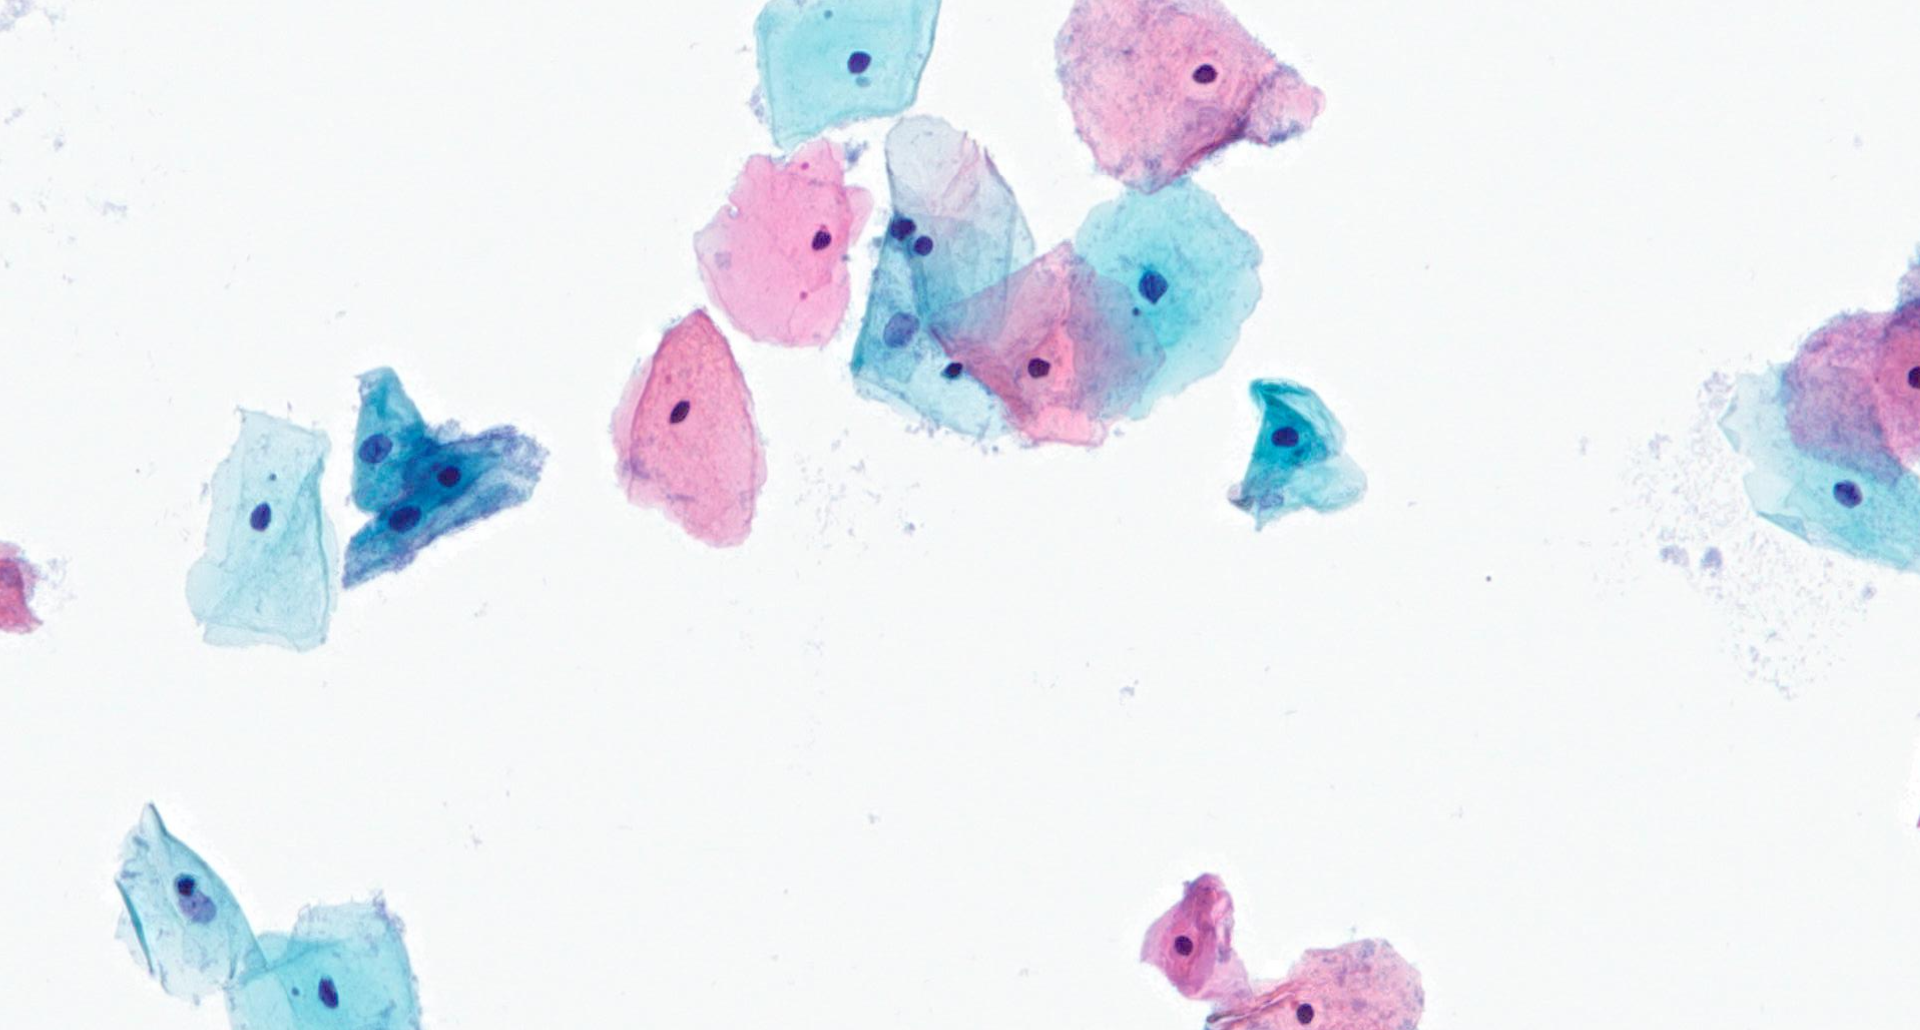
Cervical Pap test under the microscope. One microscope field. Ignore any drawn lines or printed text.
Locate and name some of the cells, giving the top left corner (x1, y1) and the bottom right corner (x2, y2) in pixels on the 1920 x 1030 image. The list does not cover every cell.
- x1=70, y1=785, x2=293, y2=1019: intermediate squamous cell(s)
- x1=113, y1=397, x2=343, y2=649: superficial squamous cell(s)
- x1=313, y1=365, x2=555, y2=629: Gardnerella vaginalis
- x1=562, y1=293, x2=803, y2=550: superficial squamous cell(s)
- x1=1096, y1=830, x2=1281, y2=1022: superficial squamous cell(s)